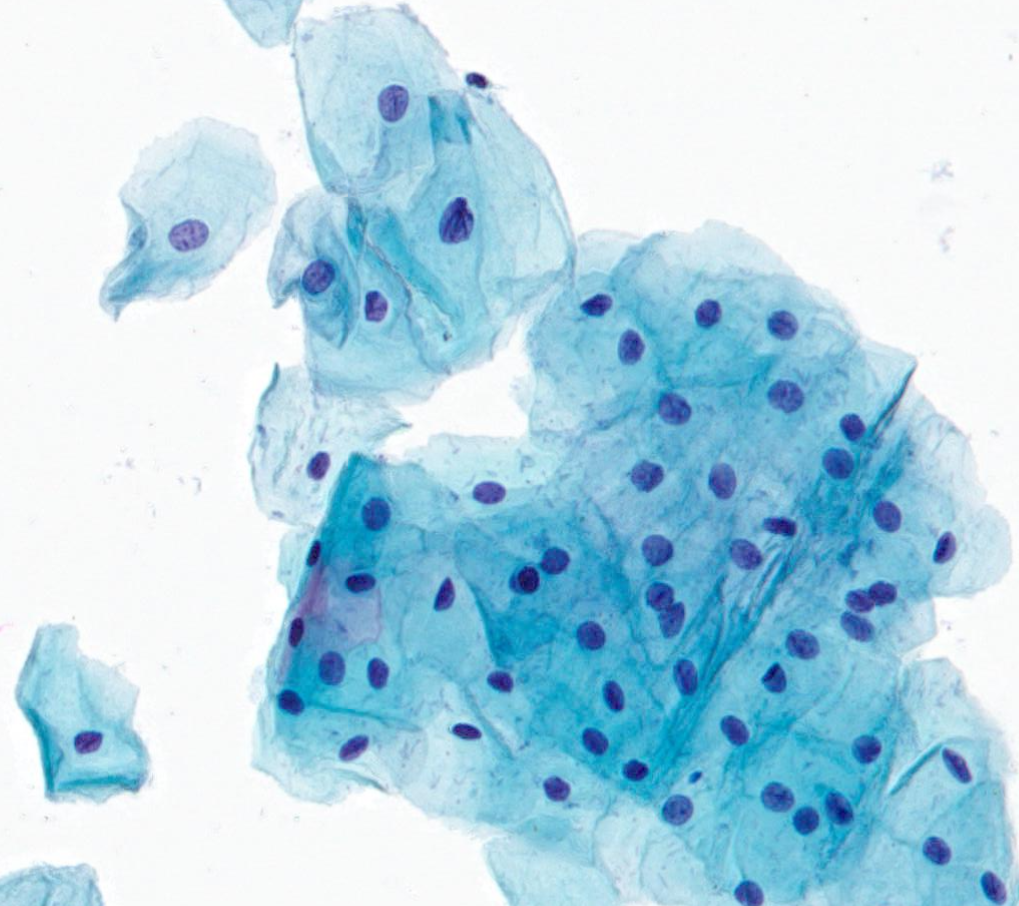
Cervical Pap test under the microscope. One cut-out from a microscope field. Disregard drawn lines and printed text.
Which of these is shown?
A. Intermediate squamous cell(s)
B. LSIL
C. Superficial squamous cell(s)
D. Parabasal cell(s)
A. Intermediate squamous cell(s)